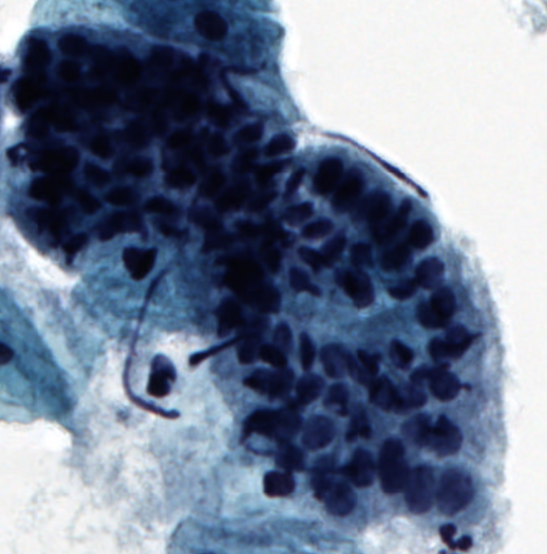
Papanicolaou-stained cervical cytology.
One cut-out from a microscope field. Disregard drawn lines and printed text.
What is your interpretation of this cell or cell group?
Seen here: endocervical glandular cell(s) (category: normal cellular component).